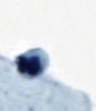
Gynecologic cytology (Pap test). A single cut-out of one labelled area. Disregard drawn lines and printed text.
This shows polymorphonuclear neutrophil(s).